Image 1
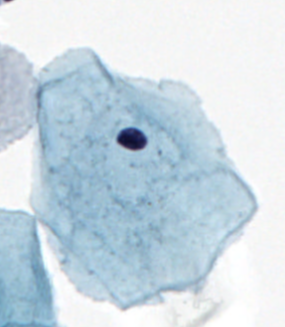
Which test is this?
Papanicolaou-stained cervical cytology.
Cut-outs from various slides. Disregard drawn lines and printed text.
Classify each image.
Read as superficial squamous cell(s).
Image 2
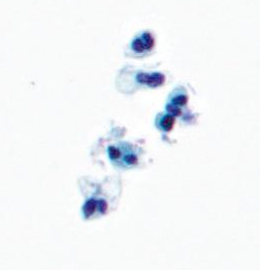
Read as neutrophil(s).
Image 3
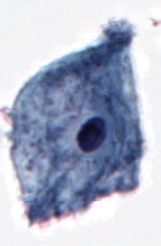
Interpretation: intermediate squamous cell(s).
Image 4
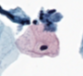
Interpretation: superficial squamous cell(s).
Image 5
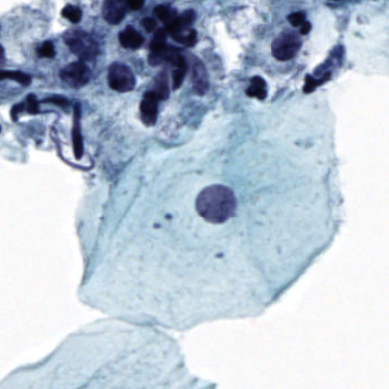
Intermediate squamous cell(s).
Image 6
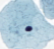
Superficial squamous cell(s).